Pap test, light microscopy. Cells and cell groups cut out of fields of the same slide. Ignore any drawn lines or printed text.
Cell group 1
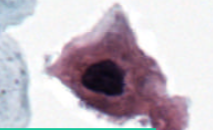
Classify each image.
Interpretation: high-grade squamous intraepithelial lesion (HSIL).
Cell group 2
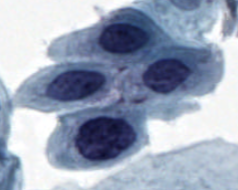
The finding here is high-grade squamous intraepithelial lesion (HSIL).
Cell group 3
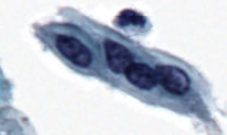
This shows high-grade squamous intraepithelial lesion (HSIL).
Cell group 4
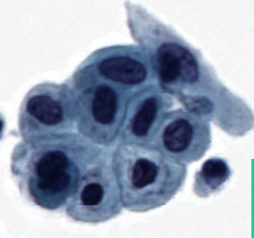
This shows high-grade squamous intraepithelial lesion (HSIL).
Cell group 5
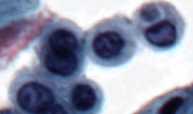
High-grade squamous intraepithelial lesion (HSIL). Category: epithelial cell abnormality, squamous.